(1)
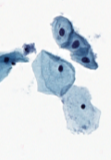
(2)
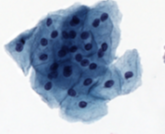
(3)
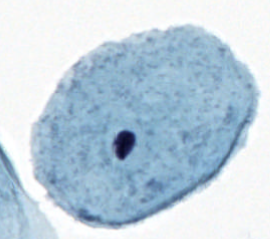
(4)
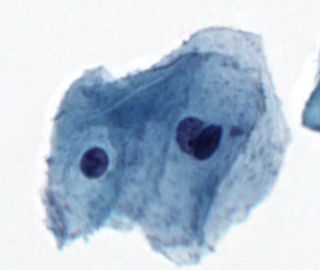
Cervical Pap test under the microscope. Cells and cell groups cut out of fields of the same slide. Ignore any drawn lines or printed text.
Image 1: intermediate squamous cell(s)
Image 2: intermediate squamous cell(s)
Image 3: superficial squamous cell(s)
Image 4: intermediate squamous cell(s)